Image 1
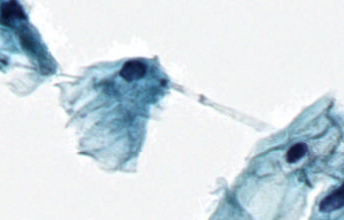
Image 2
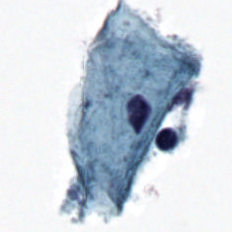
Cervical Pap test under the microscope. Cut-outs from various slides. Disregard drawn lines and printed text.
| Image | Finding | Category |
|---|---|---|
| 1 | fungal organisms morphologically consistent with Candida spp. | organism |
| 2 | superficial squamous cell(s) | normal cellular component |